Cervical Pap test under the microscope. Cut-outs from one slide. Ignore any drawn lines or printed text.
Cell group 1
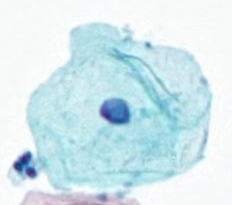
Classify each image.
The finding here is intermediate squamous cell(s).
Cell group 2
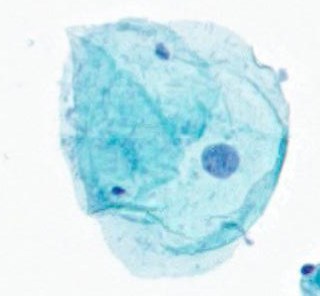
Intermediate squamous cell(s). Category: normal cellular component.
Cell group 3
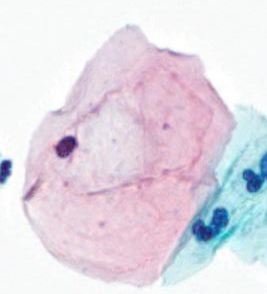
Read as superficial squamous cell(s).
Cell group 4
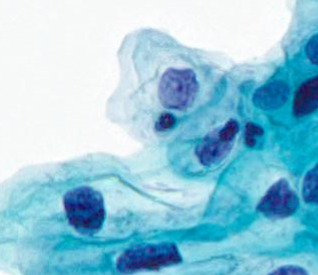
The finding here is LSIL.
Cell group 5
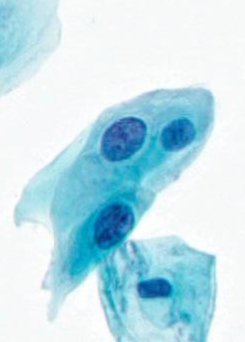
Interpretation: squamous metaplasia.